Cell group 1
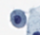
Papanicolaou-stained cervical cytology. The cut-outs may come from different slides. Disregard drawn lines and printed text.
This shows parabasal cell(s).
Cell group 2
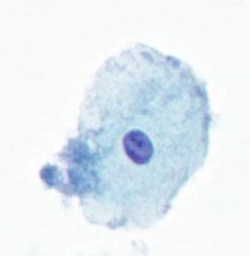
Read as intermediate squamous cell(s).